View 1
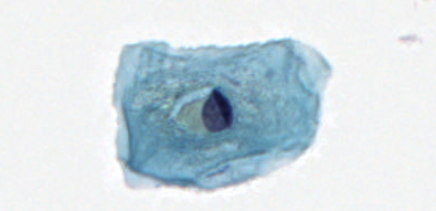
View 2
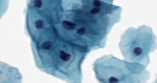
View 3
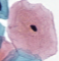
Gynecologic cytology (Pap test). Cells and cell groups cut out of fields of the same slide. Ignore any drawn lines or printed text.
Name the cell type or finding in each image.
View 1: intermediate squamous cell(s)
View 2: atypical squamous cells of undetermined significance (ASC-US)
View 3: superficial squamous cell(s)